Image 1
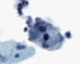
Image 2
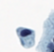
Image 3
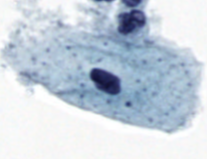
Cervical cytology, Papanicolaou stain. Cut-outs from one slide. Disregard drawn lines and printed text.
Image 1: Gardnerella vaginalis (shift in flora suggestive of bacterial vaginosis)
Image 2: atypical squamous cells, cannot exclude HSIL (ASC-H)
Image 3: intermediate squamous cell(s)